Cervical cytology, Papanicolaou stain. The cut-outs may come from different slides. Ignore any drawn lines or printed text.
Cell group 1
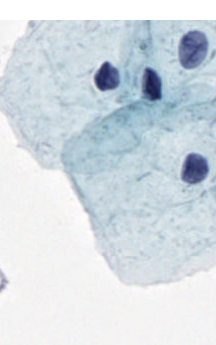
Read as intermediate squamous cell(s).
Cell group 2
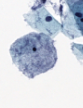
Read as Gardnerella vaginalis (shift in flora suggestive of bacterial vaginosis).
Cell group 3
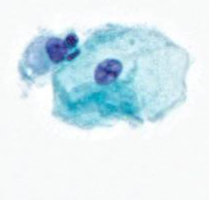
This shows intermediate squamous cell(s).